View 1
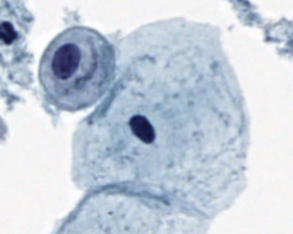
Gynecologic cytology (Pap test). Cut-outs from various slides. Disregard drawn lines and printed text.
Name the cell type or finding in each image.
Seen here: superficial squamous cell(s) (category: normal cellular component).
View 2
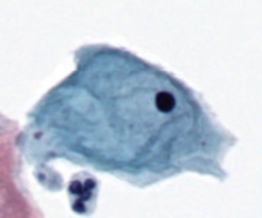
Read as superficial squamous cell(s).
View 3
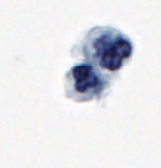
This shows neutrophil(s).